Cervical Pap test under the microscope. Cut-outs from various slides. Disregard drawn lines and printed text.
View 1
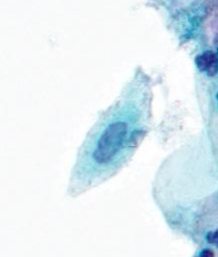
Finding: squamous metaplasia
Category: non-neoplastic finding
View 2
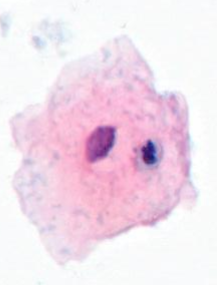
Finding: superficial squamous cell(s)
Category: normal cellular component
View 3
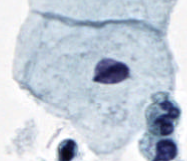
Finding: intermediate squamous cell(s)
Category: normal cellular component
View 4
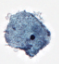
Finding: Gardnerella vaginalis (shift in flora suggestive of bacterial vaginosis)
Category: organism
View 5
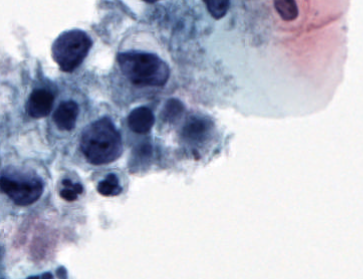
Finding: Trichomonas vaginalis
Category: organism